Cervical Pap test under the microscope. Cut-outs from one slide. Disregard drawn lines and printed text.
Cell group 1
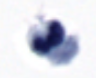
This shows polymorphonuclear neutrophil(s).
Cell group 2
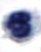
Polymorphonuclear neutrophil(s).
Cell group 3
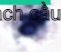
The finding here is polymorphonuclear neutrophil(s).
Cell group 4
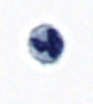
The finding here is polymorphonuclear neutrophil(s).
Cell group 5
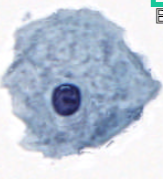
Interpretation: intermediate squamous cell(s).
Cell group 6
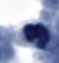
Read as polymorphonuclear neutrophil(s).
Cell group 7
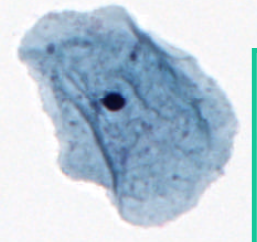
Read as superficial squamous cell(s).
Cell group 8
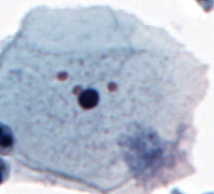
This shows superficial squamous cell(s).